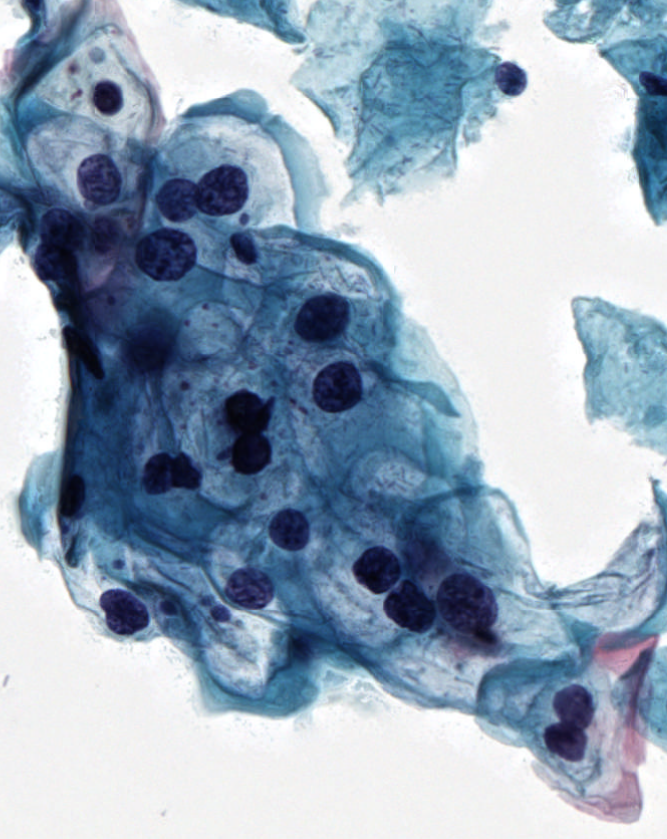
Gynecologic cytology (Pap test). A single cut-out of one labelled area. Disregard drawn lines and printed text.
Finding: LSIL
Category: epithelial cell abnormality, squamous